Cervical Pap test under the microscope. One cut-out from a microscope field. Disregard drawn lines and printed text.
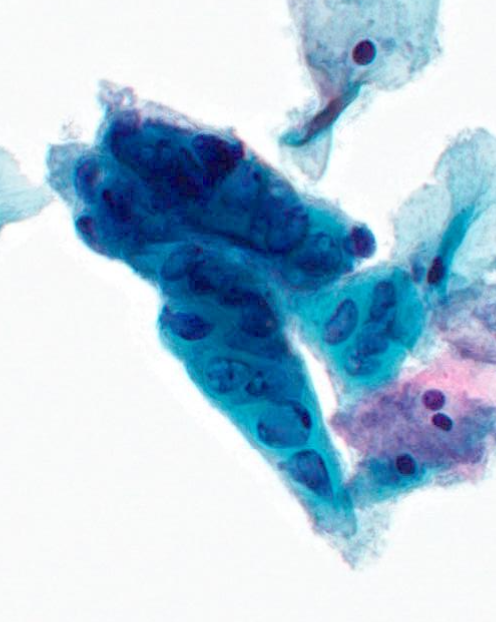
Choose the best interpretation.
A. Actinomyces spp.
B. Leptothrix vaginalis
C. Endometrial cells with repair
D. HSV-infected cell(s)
D. HSV-infected cell(s)